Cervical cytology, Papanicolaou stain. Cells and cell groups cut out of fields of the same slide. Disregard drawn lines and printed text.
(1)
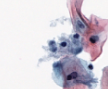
Finding: Trichomonas vaginalis
Category: organism
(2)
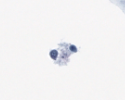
Finding: Trichomonas vaginalis
Category: organism
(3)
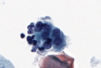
Finding: endocervical cell(s)
Category: normal cellular component
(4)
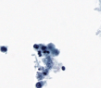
Finding: Trichomonas vaginalis
Category: organism
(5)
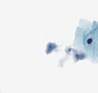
Finding: Trichomonas vaginalis
Category: organism